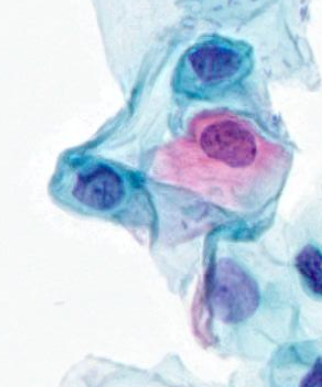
Gynecologic cytology (Pap test).
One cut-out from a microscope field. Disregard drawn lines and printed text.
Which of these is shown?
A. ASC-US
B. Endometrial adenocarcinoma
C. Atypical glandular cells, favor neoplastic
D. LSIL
D. LSIL